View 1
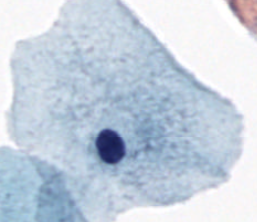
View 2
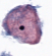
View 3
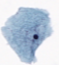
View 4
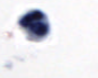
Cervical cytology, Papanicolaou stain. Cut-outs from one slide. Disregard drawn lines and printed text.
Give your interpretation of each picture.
View 1: intermediate squamous cell(s)
View 2: superficial squamous cell(s)
View 3: superficial squamous cell(s)
View 4: neutrophil(s)